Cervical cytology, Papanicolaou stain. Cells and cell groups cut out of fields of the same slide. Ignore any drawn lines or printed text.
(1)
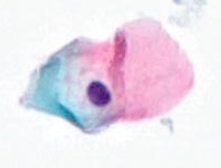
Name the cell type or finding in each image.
Superficial squamous cell(s). Category: normal cellular component.
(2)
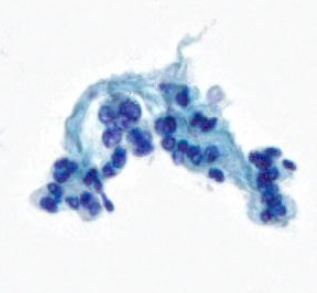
Neutrophil(s).
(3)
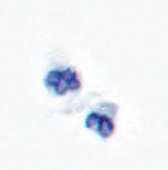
Read as neutrophil(s).
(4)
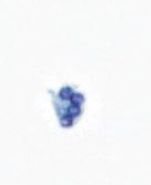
Read as neutrophil(s).
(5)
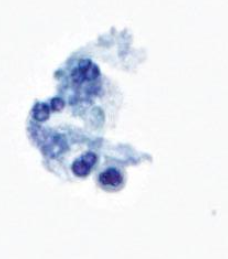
This shows neutrophil(s).
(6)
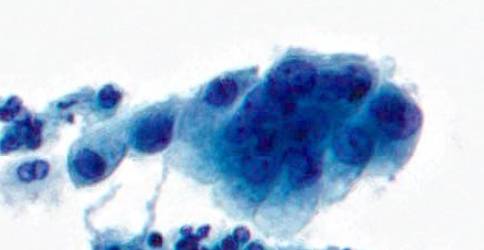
This shows endocervical cell(s).
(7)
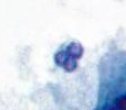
This shows neutrophil(s).
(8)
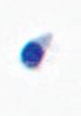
Lymphocyte(s).